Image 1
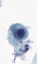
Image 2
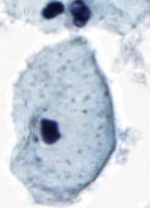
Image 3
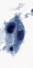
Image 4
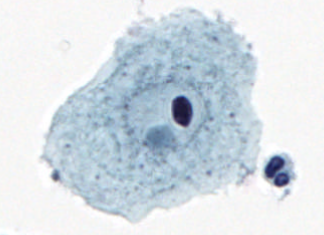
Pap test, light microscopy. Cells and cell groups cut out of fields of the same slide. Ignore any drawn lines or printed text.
Image 1: parabasal cell(s)
Image 2: superficial squamous cell(s)
Image 3: low-grade squamous intraepithelial lesion (LSIL)
Image 4: superficial squamous cell(s)